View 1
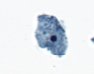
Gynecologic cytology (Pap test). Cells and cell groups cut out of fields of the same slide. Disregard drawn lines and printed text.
Gardnerella vaginalis (shift in flora suggestive of bacterial vaginosis). Category: organism.
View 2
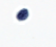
Seen here: squamous metaplasia (category: non-neoplastic finding).
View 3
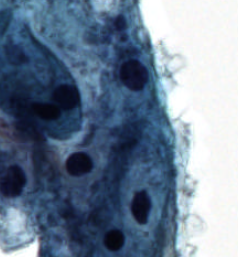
Read as intermediate squamous cell(s).